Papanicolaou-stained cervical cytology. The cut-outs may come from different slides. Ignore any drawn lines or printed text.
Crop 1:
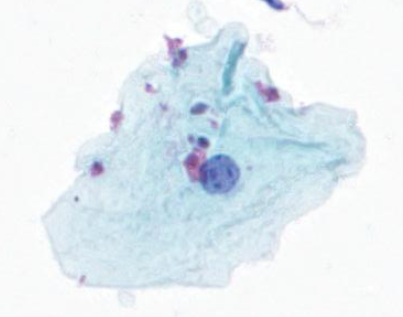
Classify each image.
Seen here: intermediate squamous cell(s) (category: normal cellular component).
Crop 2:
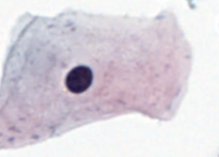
This shows superficial squamous cell(s).
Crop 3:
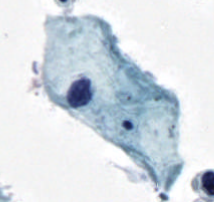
Intermediate squamous cell(s). Category: normal cellular component.
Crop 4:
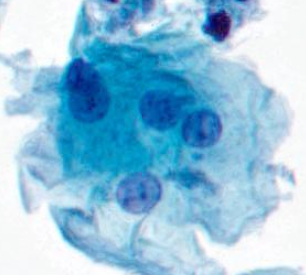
This shows intermediate squamous cell(s).
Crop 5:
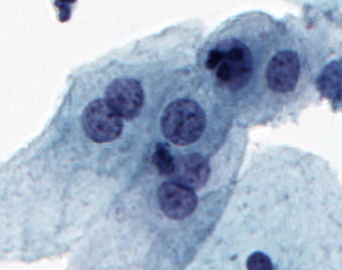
Seen here: low-grade squamous intraepithelial lesion (LSIL) (category: epithelial cell abnormality, squamous).